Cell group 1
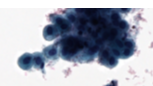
Cervical Pap test under the microscope.
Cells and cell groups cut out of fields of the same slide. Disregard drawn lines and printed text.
Finding: parabasal cell(s)
Category: normal cellular component
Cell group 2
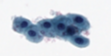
Finding: parabasal cell(s)
Category: normal cellular component
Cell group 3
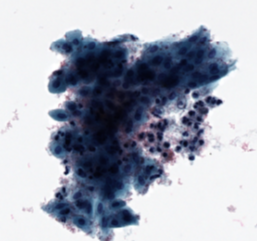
Finding: parabasal cell(s)
Category: normal cellular component
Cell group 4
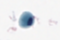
Finding: basal cell(s)
Category: normal cellular component
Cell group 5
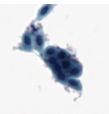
Finding: squamous metaplasia
Category: non-neoplastic finding